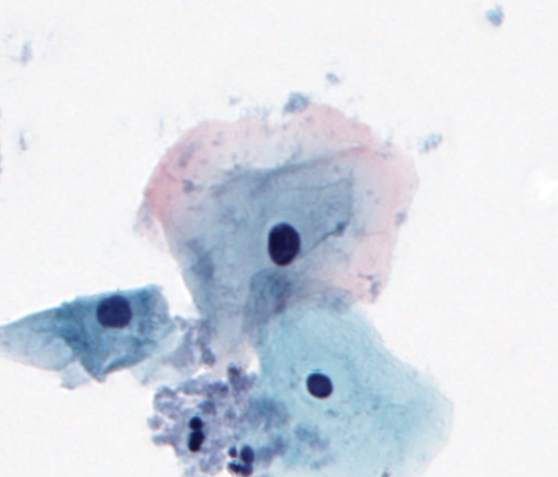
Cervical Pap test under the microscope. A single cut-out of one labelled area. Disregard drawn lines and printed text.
Seen here: shift in flora suggestive of bacterial vaginosis (category: organism).